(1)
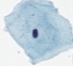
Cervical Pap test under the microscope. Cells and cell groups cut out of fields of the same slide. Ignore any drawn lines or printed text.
Read as superficial squamous cell(s).
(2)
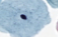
Superficial squamous cell(s). Category: normal cellular component.
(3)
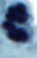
Interpretation: polymorphonuclear neutrophil(s).